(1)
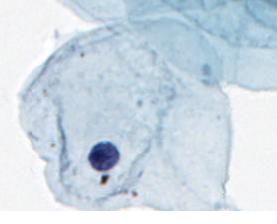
Cervical Pap test under the microscope.
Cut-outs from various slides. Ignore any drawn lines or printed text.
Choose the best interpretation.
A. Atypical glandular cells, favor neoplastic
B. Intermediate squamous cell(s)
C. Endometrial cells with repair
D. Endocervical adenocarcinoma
B. Intermediate squamous cell(s)
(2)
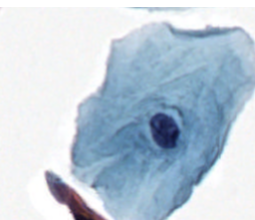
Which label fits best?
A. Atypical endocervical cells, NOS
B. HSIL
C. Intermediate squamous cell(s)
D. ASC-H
C. Intermediate squamous cell(s)
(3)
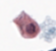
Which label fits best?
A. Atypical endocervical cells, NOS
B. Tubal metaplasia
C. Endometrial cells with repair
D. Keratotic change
D. Keratotic change